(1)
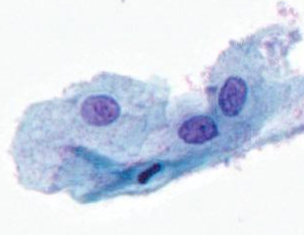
Gynecologic cytology (Pap test).
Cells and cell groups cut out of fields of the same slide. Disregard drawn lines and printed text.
Squamous metaplasia. Category: non-neoplastic finding.
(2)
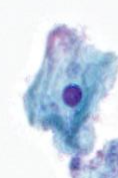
Interpretation: superficial squamous cell(s).